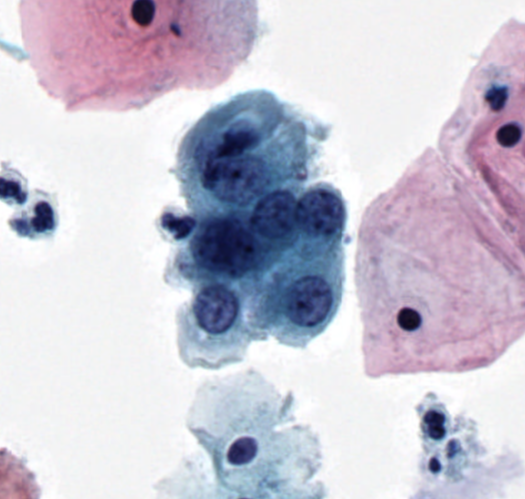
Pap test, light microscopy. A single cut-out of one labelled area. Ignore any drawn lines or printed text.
Read as parabasal cell(s).